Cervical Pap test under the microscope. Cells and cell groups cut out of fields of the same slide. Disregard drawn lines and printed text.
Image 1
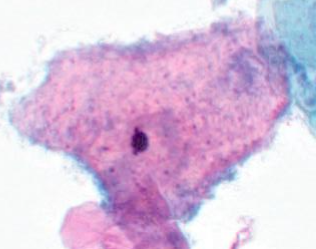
Shift in flora suggestive of bacterial vaginosis.
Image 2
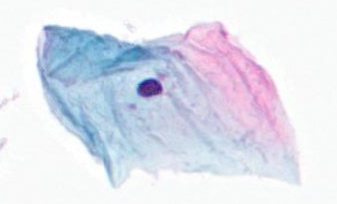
Superficial squamous cell(s). Category: normal cellular component.
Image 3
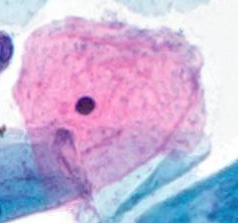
Read as superficial squamous cell(s).
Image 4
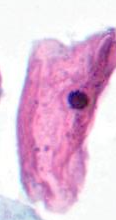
Seen here: superficial squamous cell(s) (category: normal cellular component).
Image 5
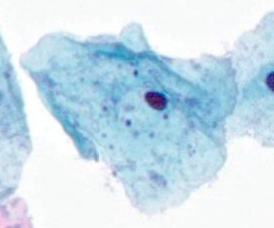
The finding here is superficial squamous cell(s).